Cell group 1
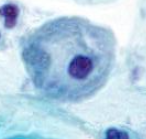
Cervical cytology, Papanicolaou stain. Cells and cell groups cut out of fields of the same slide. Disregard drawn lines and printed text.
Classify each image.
The finding here is intermediate squamous cell(s).
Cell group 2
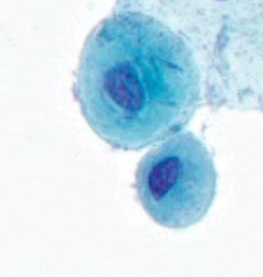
Seen here: squamous metaplasia (category: non-neoplastic finding).
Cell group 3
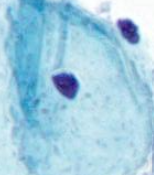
The finding here is superficial squamous cell(s).
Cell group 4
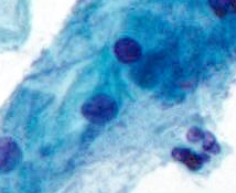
Intermediate squamous cell(s).
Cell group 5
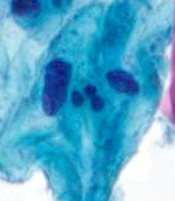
Atypical squamous cells of undetermined significance (ASC-US).
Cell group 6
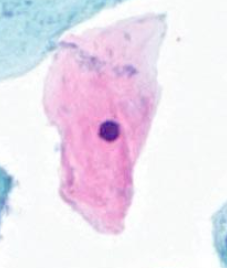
Seen here: superficial squamous cell(s) (category: normal cellular component).